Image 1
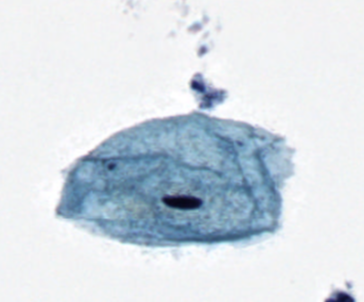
Gynecologic cytology (Pap test).
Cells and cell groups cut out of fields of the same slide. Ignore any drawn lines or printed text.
Finding: superficial squamous cell(s)
Category: normal cellular component
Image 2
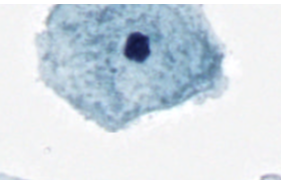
Finding: intermediate squamous cell(s)
Category: normal cellular component
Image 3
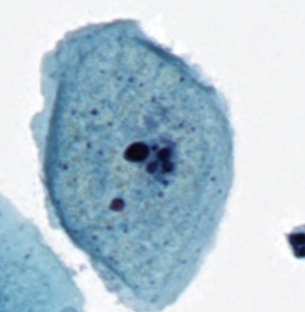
Finding: superficial squamous cell(s)
Category: normal cellular component
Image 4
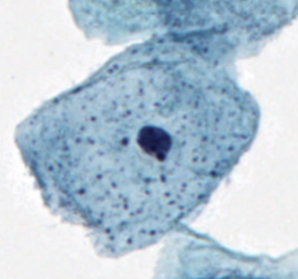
Finding: intermediate squamous cell(s)
Category: normal cellular component